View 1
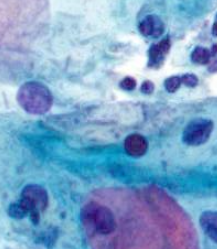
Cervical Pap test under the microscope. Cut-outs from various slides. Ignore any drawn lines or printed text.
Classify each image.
Seen here: shift in flora suggestive of bacterial vaginosis (category: organism).
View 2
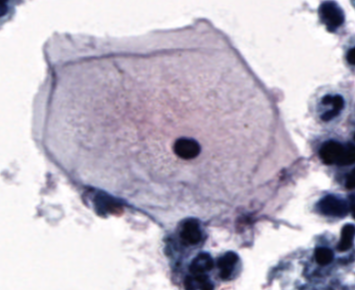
Superficial squamous cell(s). Category: normal cellular component.
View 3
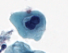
This shows atypical squamous cells of undetermined significance (ASC-US).